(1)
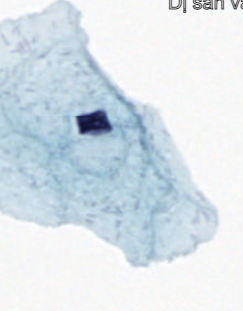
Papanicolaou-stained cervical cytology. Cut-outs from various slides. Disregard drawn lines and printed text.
{"finding": "superficial squamous cell(s)", "category": "normal cellular component"}
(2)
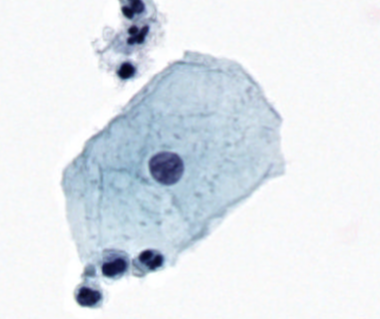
{"finding": "intermediate squamous cell(s)", "category": "normal cellular component"}
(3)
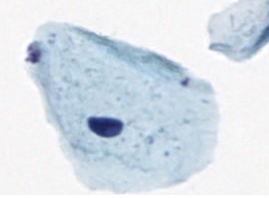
{"finding": "intermediate squamous cell(s)", "category": "normal cellular component"}
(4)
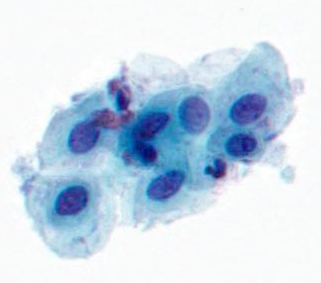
{"finding": "parabasal cell(s)", "category": "normal cellular component"}
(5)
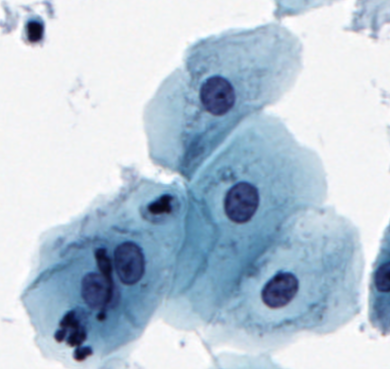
{"finding": "intermediate squamous cell(s)", "category": "normal cellular component"}